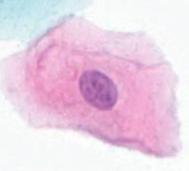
Pap test, light microscopy.
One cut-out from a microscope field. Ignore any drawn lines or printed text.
Finding: keratotic change
Category: non-neoplastic finding